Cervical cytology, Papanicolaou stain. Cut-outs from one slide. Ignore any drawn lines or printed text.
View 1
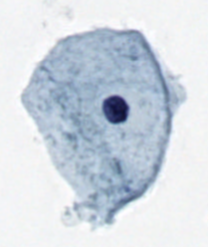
This shows superficial squamous cell(s).
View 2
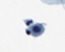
Interpretation: parabasal cell(s).
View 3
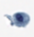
The finding here is parabasal cell(s).
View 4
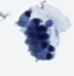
This shows endocervical glandular cell(s).
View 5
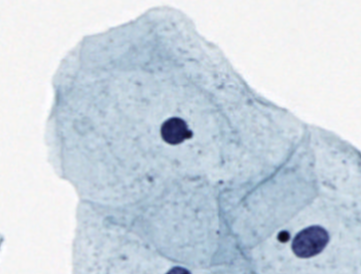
The finding here is superficial squamous cell(s).
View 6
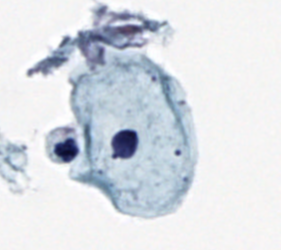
Superficial squamous cell(s). Category: normal cellular component.
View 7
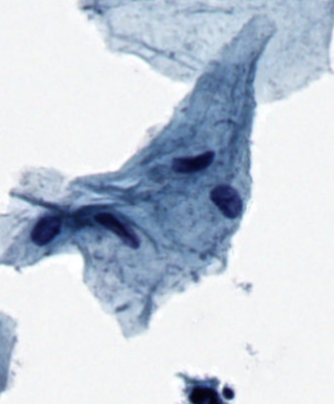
Superficial squamous cell(s).
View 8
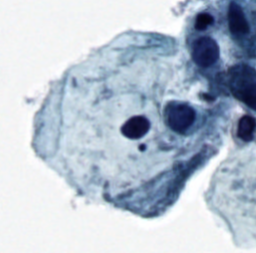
Seen here: superficial squamous cell(s) (category: normal cellular component).